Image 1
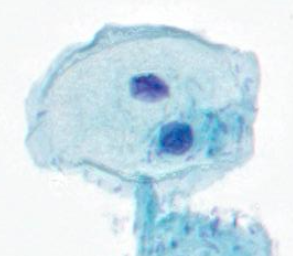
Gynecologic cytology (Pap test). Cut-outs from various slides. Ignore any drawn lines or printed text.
Intermediate squamous cell(s).
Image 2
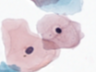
Read as superficial squamous cell(s).
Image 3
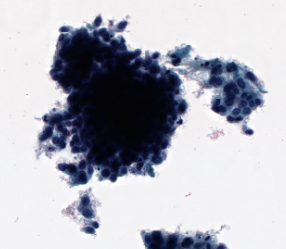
Interpretation: ASC-H.
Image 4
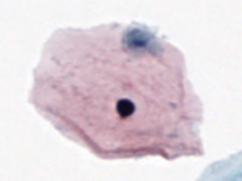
Superficial squamous cell(s).
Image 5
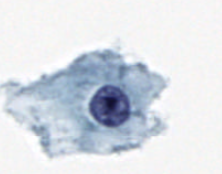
Seen here: intermediate squamous cell(s) (category: normal cellular component).